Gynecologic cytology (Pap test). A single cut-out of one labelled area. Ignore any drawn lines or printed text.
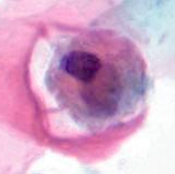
Finding: atypical squamous cells of undetermined significance (ASC-US)
Category: epithelial cell abnormality, squamous